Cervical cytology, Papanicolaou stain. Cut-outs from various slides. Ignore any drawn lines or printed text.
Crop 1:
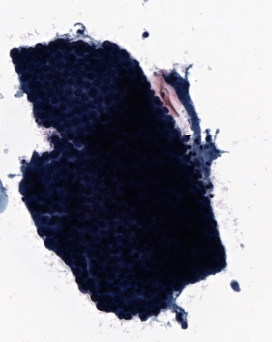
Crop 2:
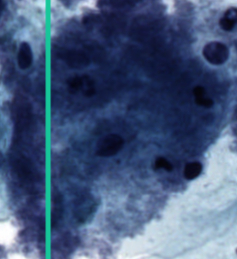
Crop 1: endometrial cells
Crop 2: shift in flora suggestive of bacterial vaginosis